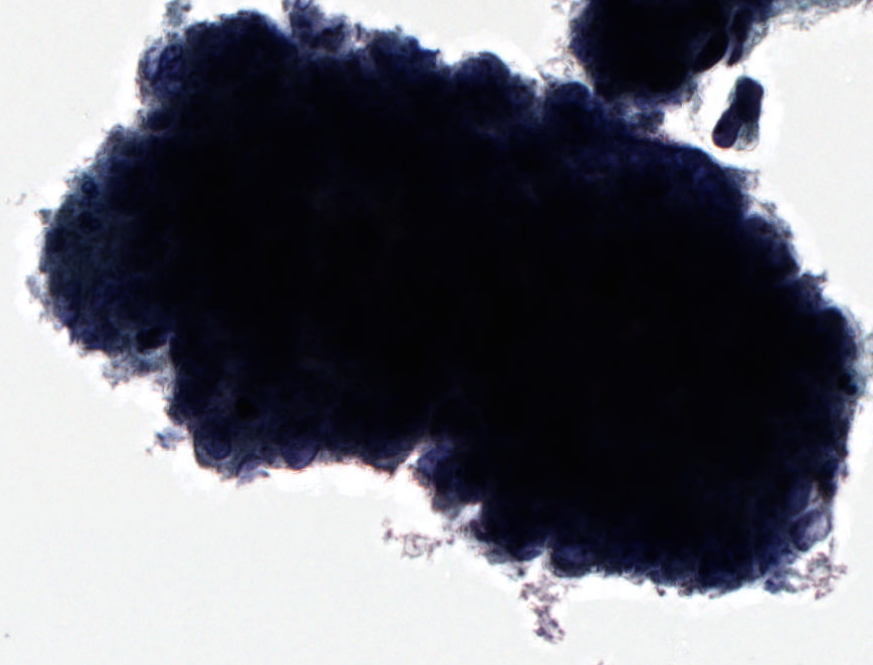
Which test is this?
Pap test, light microscopy.
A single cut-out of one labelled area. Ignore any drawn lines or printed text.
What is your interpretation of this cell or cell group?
Interpretation: high-grade squamous intraepithelial lesion (HSIL).